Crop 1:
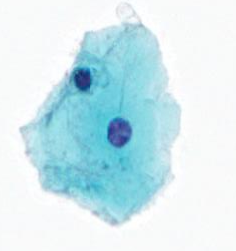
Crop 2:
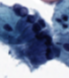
Cervical cytology, Papanicolaou stain.
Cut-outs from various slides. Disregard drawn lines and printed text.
Crop 1: intermediate squamous cell(s)
Crop 2: endocervical glandular cell(s)